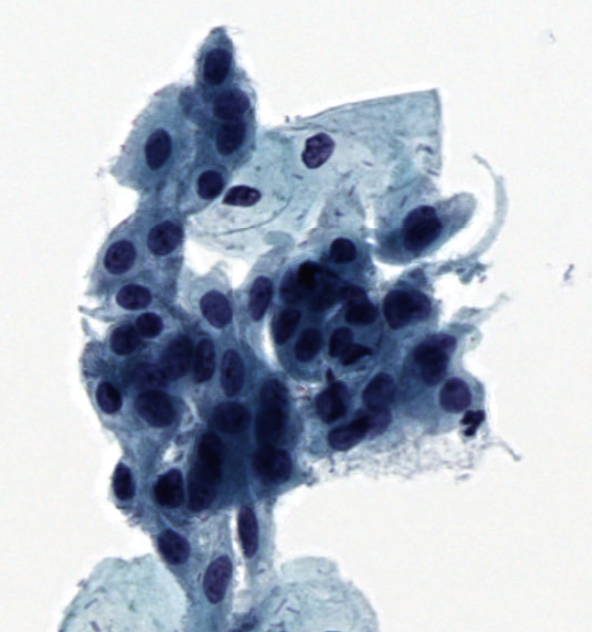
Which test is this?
Pap test, light microscopy.
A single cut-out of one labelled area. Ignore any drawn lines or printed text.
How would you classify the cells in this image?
Squamous metaplasia. Category: non-neoplastic finding.